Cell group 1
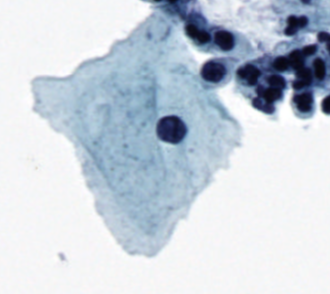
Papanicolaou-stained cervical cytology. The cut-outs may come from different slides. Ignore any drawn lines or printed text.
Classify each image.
Seen here: superficial squamous cell(s) (category: normal cellular component).
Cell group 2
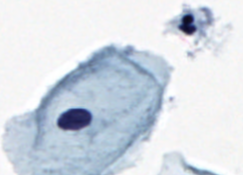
This shows intermediate squamous cell(s).
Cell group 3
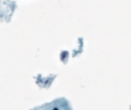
Seen here: Trichomonas vaginalis (category: organism).
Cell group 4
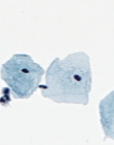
Intermediate squamous cell(s). Category: normal cellular component.
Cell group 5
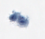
Trichomonas vaginalis.